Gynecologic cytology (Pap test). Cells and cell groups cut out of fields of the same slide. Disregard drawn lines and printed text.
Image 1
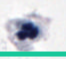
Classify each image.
The finding here is polymorphonuclear neutrophil(s).
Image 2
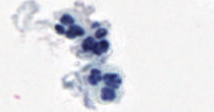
This shows polymorphonuclear neutrophil(s).
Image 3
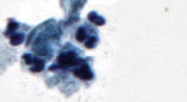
Interpretation: polymorphonuclear neutrophil(s).
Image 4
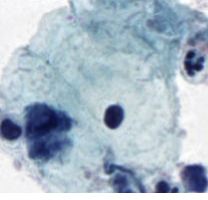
This shows intermediate squamous cell(s).
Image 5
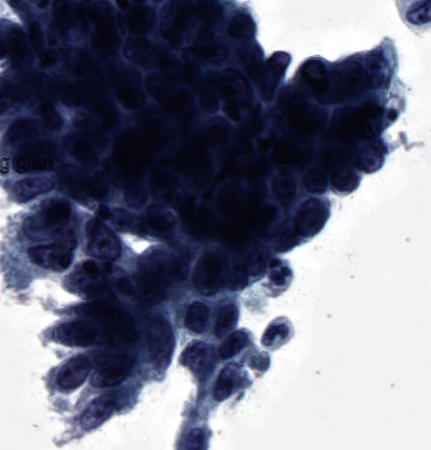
Atypical glandular cells, favor neoplastic (AGC-FN). Category: epithelial cell abnormality, glandular.
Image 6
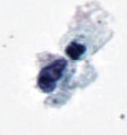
Interpretation: polymorphonuclear neutrophil(s).